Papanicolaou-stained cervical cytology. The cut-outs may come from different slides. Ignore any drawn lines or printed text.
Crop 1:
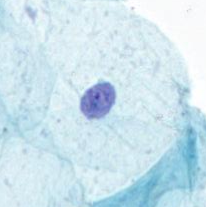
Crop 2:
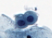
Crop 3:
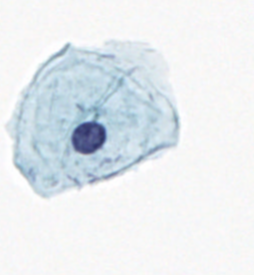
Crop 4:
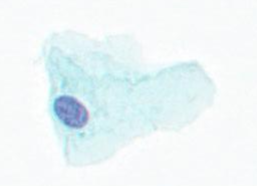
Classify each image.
Crop 1: intermediate squamous cell(s)
Crop 2: parabasal cell(s)
Crop 3: intermediate squamous cell(s)
Crop 4: intermediate squamous cell(s)